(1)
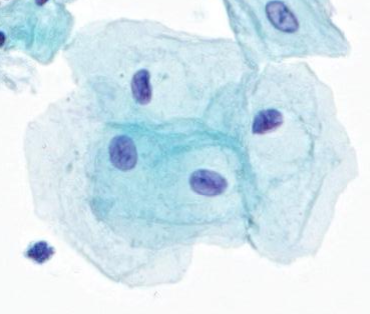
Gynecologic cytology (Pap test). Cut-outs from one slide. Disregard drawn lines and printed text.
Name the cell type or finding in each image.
Seen here: intermediate squamous cell(s) (category: normal cellular component).
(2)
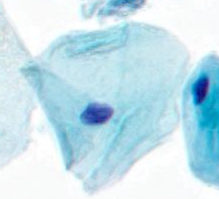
Intermediate squamous cell(s). Category: normal cellular component.
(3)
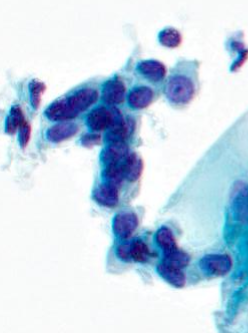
Interpretation: atypical squamous cells, cannot exclude HSIL (ASC-H).